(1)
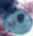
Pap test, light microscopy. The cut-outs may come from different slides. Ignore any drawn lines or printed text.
The finding here is parabasal cell(s).
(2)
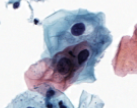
Interpretation: low-grade squamous intraepithelial lesion (LSIL).
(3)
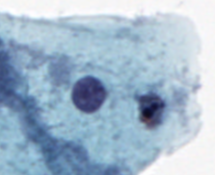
The finding here is intermediate squamous cell(s).
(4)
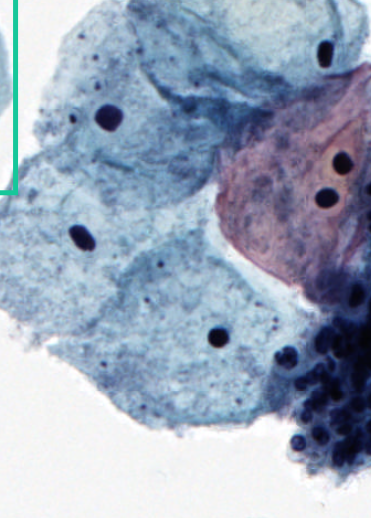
Seen here: Gardnerella vaginalis (shift in flora suggestive of bacterial vaginosis) (category: organism).
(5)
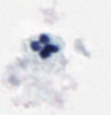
Neutrophil(s).